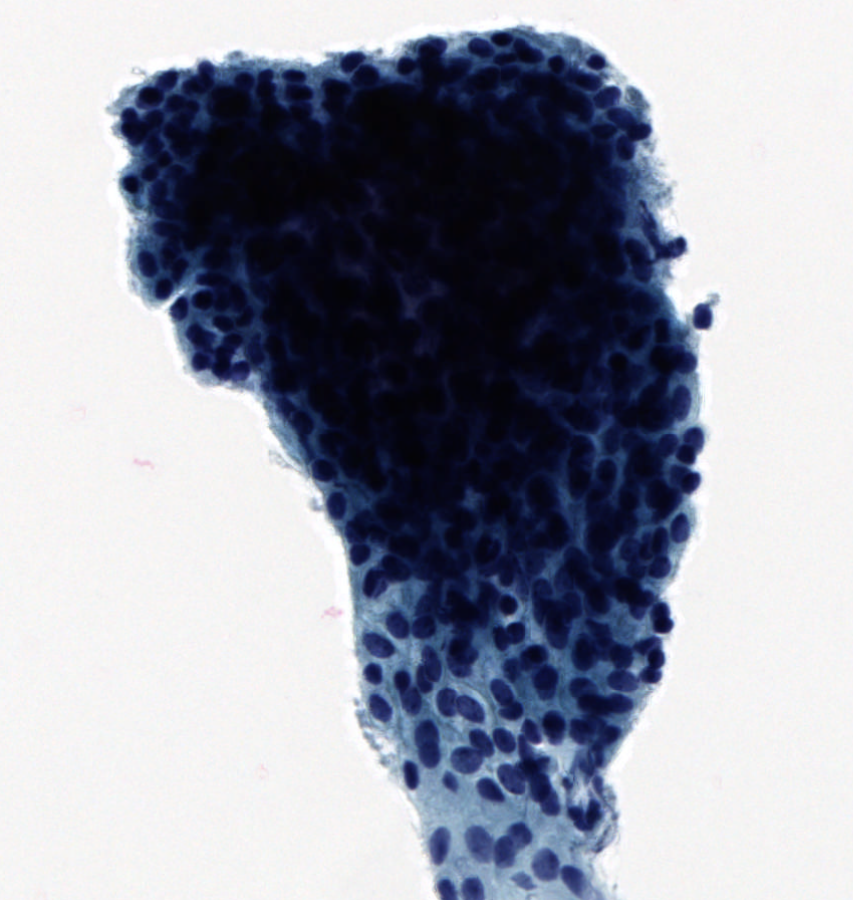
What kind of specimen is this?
Papanicolaou-stained cervical cytology.
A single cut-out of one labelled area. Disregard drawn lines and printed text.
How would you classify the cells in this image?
This shows parabasal cell(s).